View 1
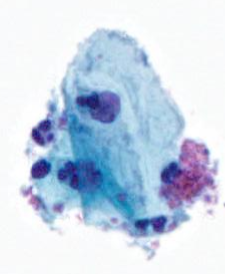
Cervical cytology, Papanicolaou stain.
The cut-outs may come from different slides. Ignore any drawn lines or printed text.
{"finding": "intermediate squamous cell(s)", "category": "normal cellular component"}
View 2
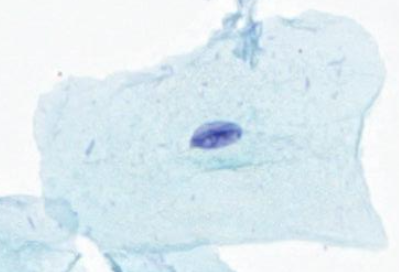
{"finding": "intermediate squamous cell(s)", "category": "normal cellular component"}
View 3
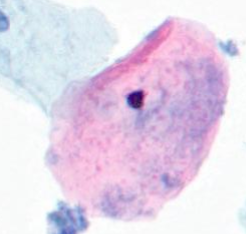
{"finding": "superficial squamous cell(s)", "category": "normal cellular component"}
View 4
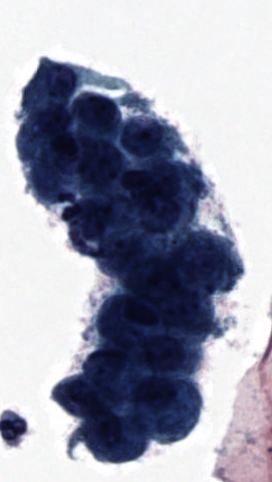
{"finding": "endocervical cells with repair", "category": "non-neoplastic finding"}
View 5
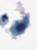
{"finding": "squamous metaplasia", "category": "non-neoplastic finding"}